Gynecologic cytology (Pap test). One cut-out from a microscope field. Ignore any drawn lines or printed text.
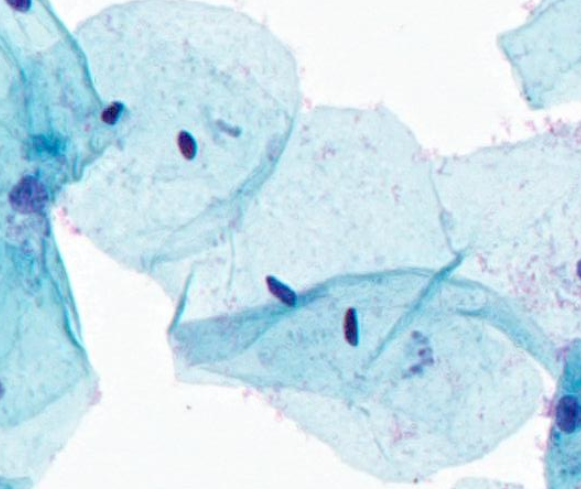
This shows superficial squamous cell(s).